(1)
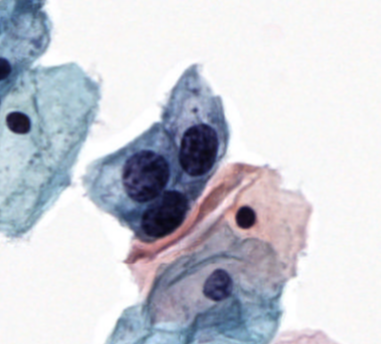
Cervical cytology, Papanicolaou stain.
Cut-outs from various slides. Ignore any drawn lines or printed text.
The finding here is LSIL.
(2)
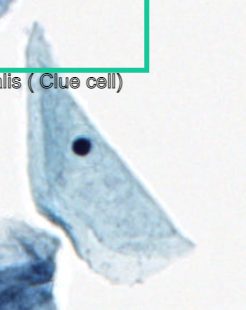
Seen here: superficial squamous cell(s) (category: normal cellular component).
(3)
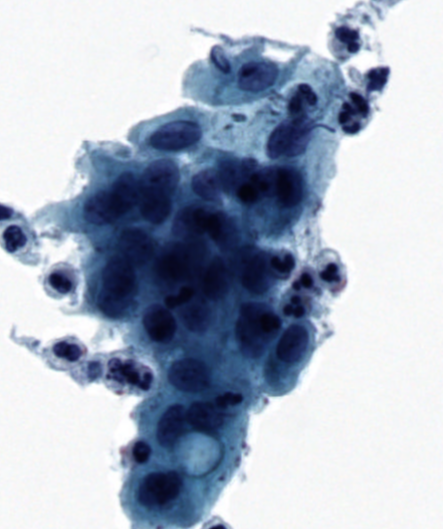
Seen here: squamous metaplasia (category: non-neoplastic finding).
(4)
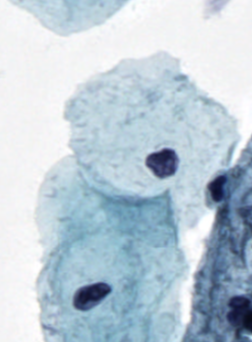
This shows intermediate squamous cell(s).
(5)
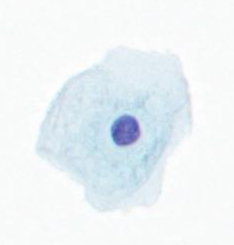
Intermediate squamous cell(s).
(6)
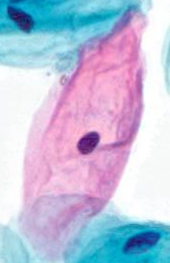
The finding here is superficial squamous cell(s).
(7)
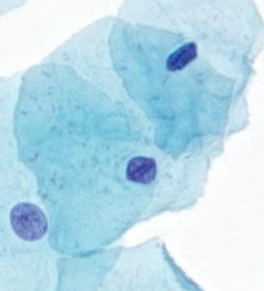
Intermediate squamous cell(s). Category: normal cellular component.
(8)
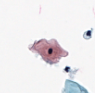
Read as keratotic change.